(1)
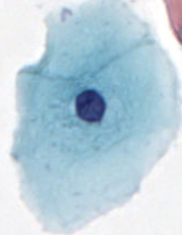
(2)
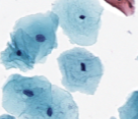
Cervical Pap test under the microscope.
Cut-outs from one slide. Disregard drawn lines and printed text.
Image 1: intermediate squamous cell(s)
Image 2: intermediate squamous cell(s)